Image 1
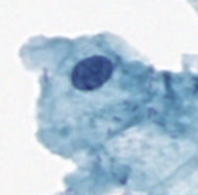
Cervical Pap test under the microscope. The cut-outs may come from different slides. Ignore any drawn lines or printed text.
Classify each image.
Interpretation: intermediate squamous cell(s).
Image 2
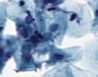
Read as fungal organisms morphologically consistent with Candida spp.
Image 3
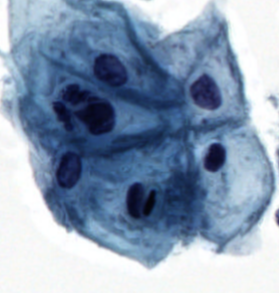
Intermediate squamous cell(s).
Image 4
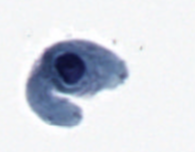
This shows squamous metaplasia.
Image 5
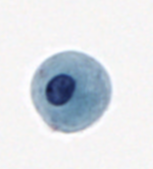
Parabasal cell(s). Category: normal cellular component.
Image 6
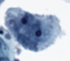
Seen here: shift in flora suggestive of bacterial vaginosis (category: organism).